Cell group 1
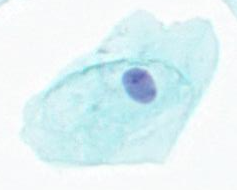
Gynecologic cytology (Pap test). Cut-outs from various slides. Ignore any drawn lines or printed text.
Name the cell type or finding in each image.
Intermediate squamous cell(s).
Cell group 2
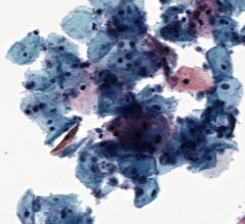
Seen here: shift in flora suggestive of bacterial vaginosis (category: organism).
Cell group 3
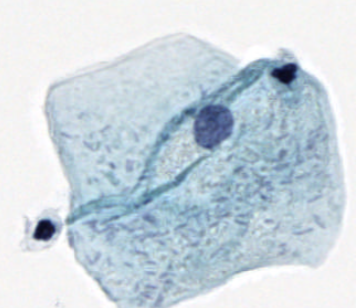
Seen here: intermediate squamous cell(s) (category: normal cellular component).
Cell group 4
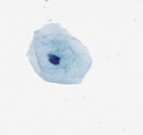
Interpretation: intermediate squamous cell(s).
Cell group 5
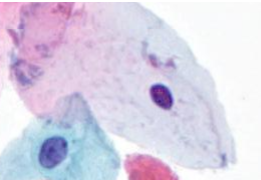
Interpretation: superficial squamous cell(s).
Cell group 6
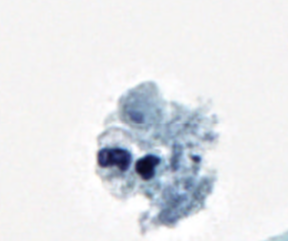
Seen here: Trichomonas vaginalis (category: organism).